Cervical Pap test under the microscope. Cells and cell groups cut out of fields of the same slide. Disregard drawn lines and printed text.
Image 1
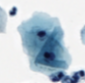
Seen here: intermediate squamous cell(s) (category: normal cellular component).
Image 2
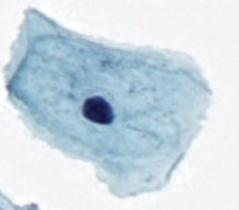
This shows intermediate squamous cell(s).
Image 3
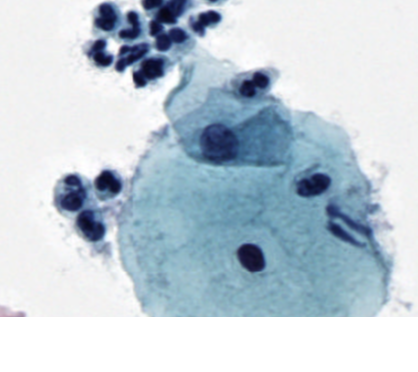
Superficial squamous cell(s).
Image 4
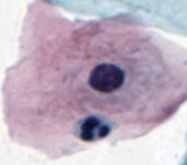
Intermediate squamous cell(s).
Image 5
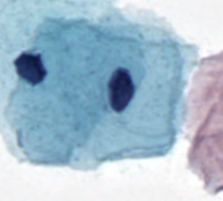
Intermediate squamous cell(s). Category: normal cellular component.